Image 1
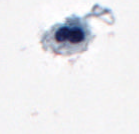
Papanicolaou-stained cervical cytology.
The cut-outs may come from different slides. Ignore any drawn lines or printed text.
Neutrophil(s).
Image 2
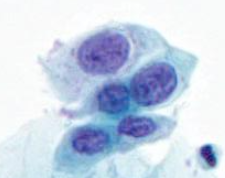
Parabasal cell(s).